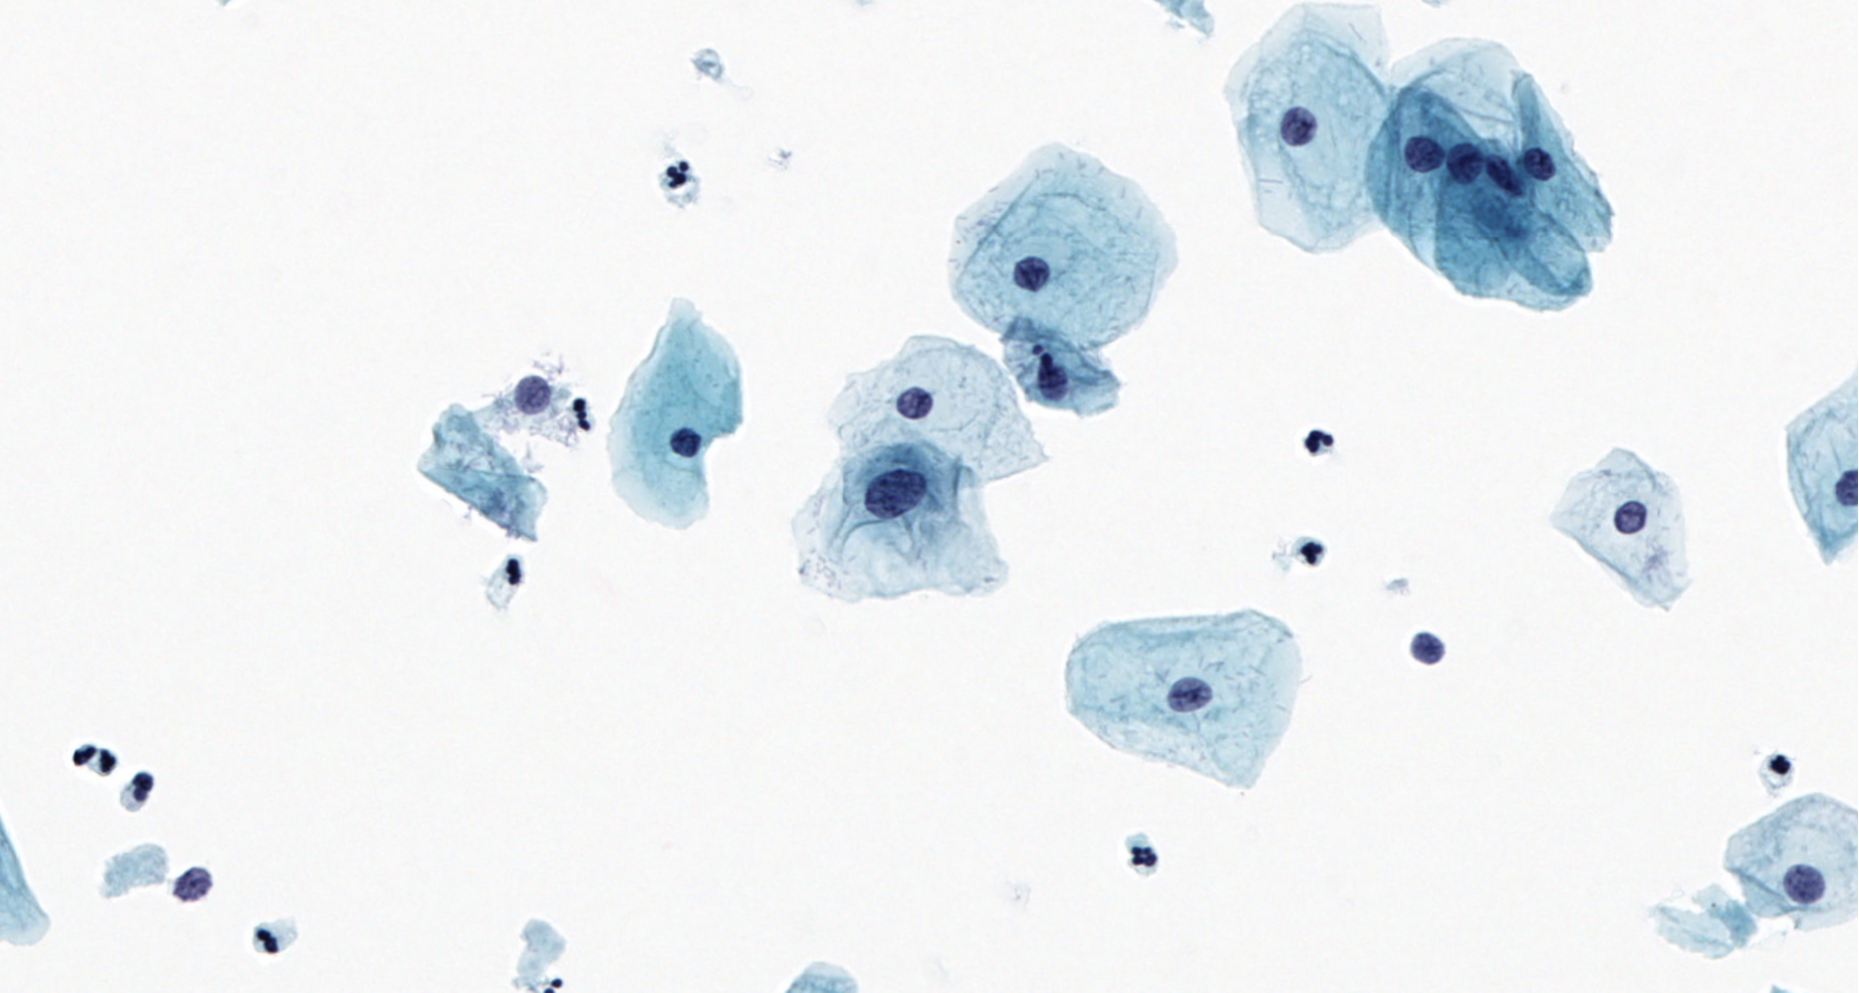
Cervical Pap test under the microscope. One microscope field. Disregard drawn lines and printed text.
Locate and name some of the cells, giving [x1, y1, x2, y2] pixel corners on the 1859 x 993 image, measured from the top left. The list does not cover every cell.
- [39, 716, 179, 838]: polymorphonuclear neutrophil(s)
- [238, 908, 328, 980]: polymorphonuclear neutrophil(s)
- [394, 239, 756, 596]: intermediate squamous cell(s)
- [614, 133, 740, 216]: polymorphonuclear neutrophil(s)
- [797, 126, 1182, 626]: intermediate squamous cell(s)
- [1072, 583, 1332, 821]: intermediate squamous cell(s)
- [1120, 843, 1184, 904]: polymorphonuclear neutrophil(s)
- [1236, 0, 1643, 347]: intermediate squamous cell(s)
- [1247, 391, 1367, 585]: polymorphonuclear neutrophil(s)
- [1516, 395, 1712, 637]: intermediate squamous cell(s)
- [1710, 775, 1859, 939]: intermediate squamous cell(s)
- [1741, 738, 1815, 788]: polymorphonuclear neutrophil(s)